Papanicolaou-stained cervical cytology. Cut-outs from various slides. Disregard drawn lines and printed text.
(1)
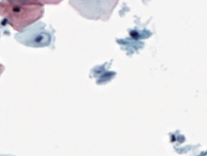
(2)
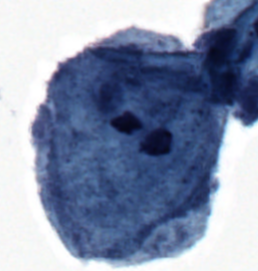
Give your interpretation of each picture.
Image 1: Trichomonas vaginalis
Image 2: shift in flora suggestive of bacterial vaginosis